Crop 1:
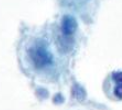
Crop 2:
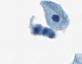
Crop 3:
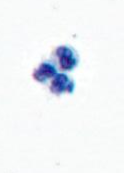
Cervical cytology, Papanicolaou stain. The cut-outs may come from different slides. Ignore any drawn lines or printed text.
Crop 1: Trichomonas vaginalis
Crop 2: Trichomonas vaginalis
Crop 3: polymorphonuclear neutrophil(s)